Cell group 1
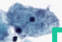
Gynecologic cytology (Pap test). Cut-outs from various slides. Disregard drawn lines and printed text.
Seen here: shift in flora suggestive of bacterial vaginosis (category: organism).
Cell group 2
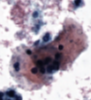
Shift in flora suggestive of bacterial vaginosis. Category: organism.
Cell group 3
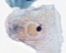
Interpretation: superficial squamous cell(s).